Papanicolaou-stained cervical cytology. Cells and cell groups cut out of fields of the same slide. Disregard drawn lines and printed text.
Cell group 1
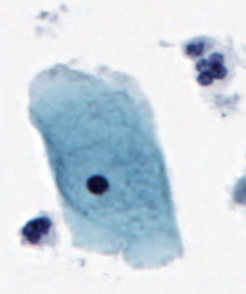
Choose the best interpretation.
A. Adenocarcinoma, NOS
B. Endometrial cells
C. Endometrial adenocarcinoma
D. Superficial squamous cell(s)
D. Superficial squamous cell(s)
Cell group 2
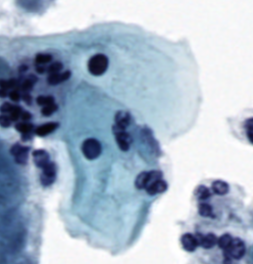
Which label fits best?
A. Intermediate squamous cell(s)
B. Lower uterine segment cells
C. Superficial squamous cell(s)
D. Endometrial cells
C. Superficial squamous cell(s)
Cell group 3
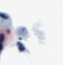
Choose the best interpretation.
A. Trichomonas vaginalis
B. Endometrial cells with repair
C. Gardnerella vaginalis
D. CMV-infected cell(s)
A. Trichomonas vaginalis